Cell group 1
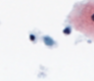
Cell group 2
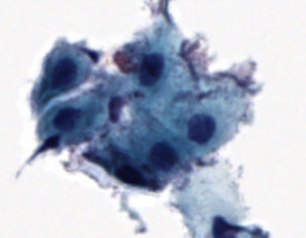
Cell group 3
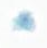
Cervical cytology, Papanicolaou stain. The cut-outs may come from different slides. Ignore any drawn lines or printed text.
Cell group 1: Trichomonas vaginalis
Cell group 2: squamous metaplasia
Cell group 3: Trichomonas vaginalis